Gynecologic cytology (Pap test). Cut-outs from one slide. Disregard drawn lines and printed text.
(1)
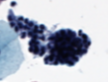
Read as endocervical cell(s).
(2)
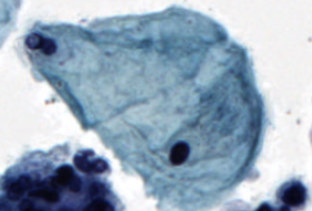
Read as superficial squamous cell(s).
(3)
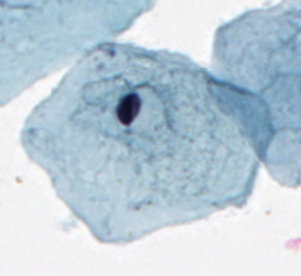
Read as superficial squamous cell(s).
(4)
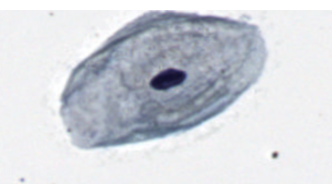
Seen here: superficial squamous cell(s) (category: normal cellular component).
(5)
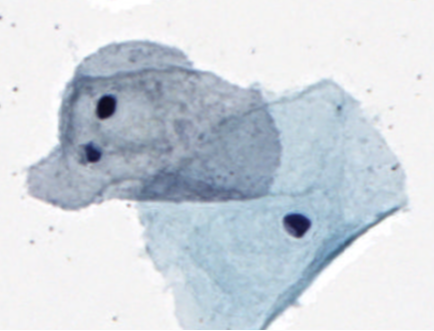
Seen here: superficial squamous cell(s) (category: normal cellular component).
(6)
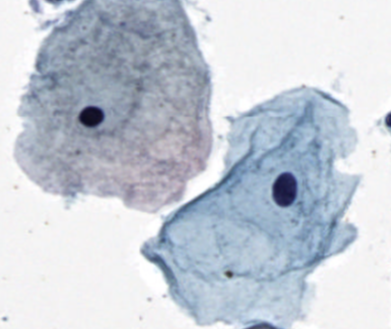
Read as superficial squamous cell(s).